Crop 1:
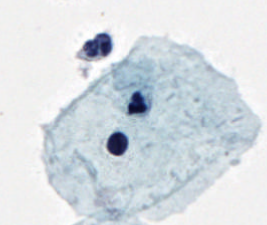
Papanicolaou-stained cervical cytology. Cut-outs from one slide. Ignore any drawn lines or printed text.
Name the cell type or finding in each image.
Read as intermediate squamous cell(s).
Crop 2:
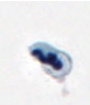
The finding here is neutrophil(s).
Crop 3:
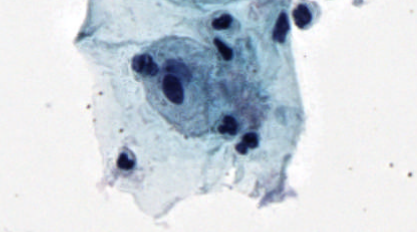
Seen here: intermediate squamous cell(s) (category: normal cellular component).
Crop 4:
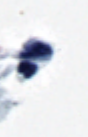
Neutrophil(s).
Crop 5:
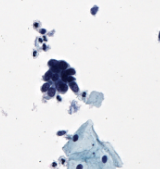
Interpretation: atypical glandular cells, favor neoplastic.
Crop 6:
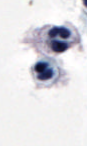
Neutrophil(s).
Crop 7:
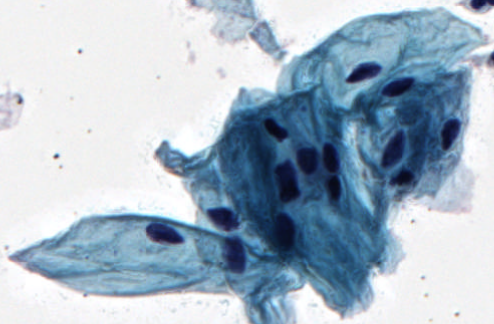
Interpretation: intermediate squamous cell(s).
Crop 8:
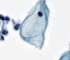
The finding here is intermediate squamous cell(s).